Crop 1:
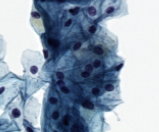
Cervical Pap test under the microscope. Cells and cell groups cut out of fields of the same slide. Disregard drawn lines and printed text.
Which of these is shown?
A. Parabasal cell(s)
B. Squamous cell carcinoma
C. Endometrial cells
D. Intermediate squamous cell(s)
D. Intermediate squamous cell(s)
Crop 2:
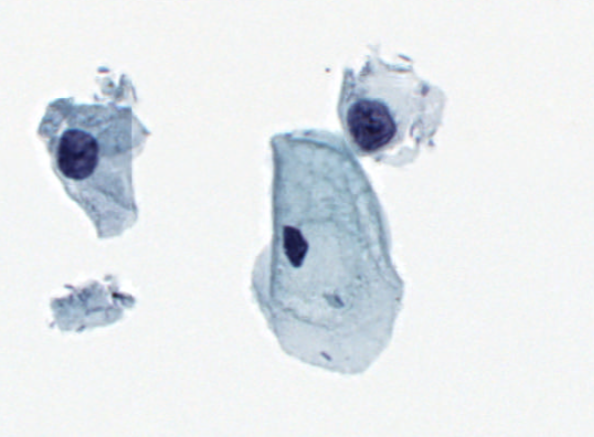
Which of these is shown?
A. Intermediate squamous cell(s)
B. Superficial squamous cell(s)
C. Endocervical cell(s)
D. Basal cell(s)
A. Intermediate squamous cell(s)
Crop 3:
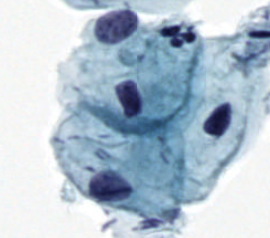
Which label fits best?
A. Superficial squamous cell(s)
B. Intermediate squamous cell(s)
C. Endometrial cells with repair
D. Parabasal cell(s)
B. Intermediate squamous cell(s)